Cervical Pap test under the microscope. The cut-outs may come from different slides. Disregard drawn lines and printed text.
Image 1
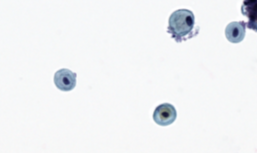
Read as parabasal cell(s).
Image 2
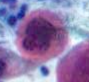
The finding here is high-grade squamous intraepithelial lesion (HSIL).
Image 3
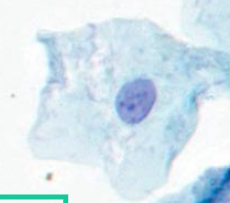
Read as intermediate squamous cell(s).
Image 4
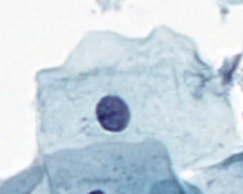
Intermediate squamous cell(s). Category: normal cellular component.
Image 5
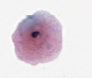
The finding here is superficial squamous cell(s).